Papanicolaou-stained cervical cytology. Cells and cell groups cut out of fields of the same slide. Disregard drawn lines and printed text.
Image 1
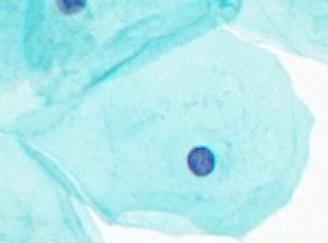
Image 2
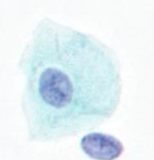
Image 1: superficial squamous cell(s)
Image 2: atypical squamous cells of undetermined significance (ASC-US)